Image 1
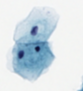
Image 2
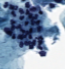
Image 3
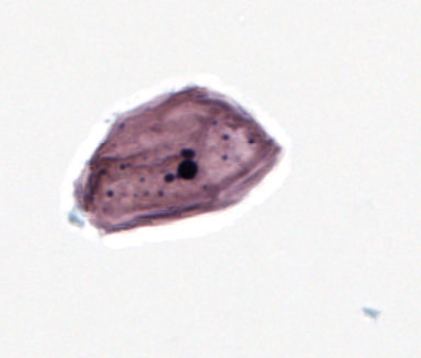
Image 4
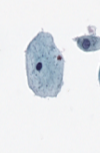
Pap test, light microscopy.
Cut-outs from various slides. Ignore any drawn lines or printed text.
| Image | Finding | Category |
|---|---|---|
| 1 | superficial squamous cell(s) | normal cellular component |
| 2 | polymorphonuclear neutrophil(s) | - |
| 3 | superficial squamous cell(s) | normal cellular component |
| 4 | superficial squamous cell(s) | normal cellular component |